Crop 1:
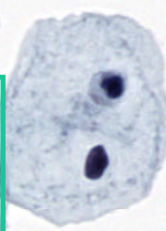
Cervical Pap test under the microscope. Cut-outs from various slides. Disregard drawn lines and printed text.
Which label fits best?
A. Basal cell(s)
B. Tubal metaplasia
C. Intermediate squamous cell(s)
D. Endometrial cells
C. Intermediate squamous cell(s)
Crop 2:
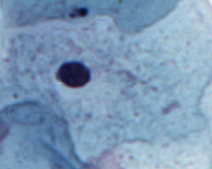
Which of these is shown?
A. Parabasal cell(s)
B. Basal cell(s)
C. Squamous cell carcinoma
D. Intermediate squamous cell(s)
D. Intermediate squamous cell(s)